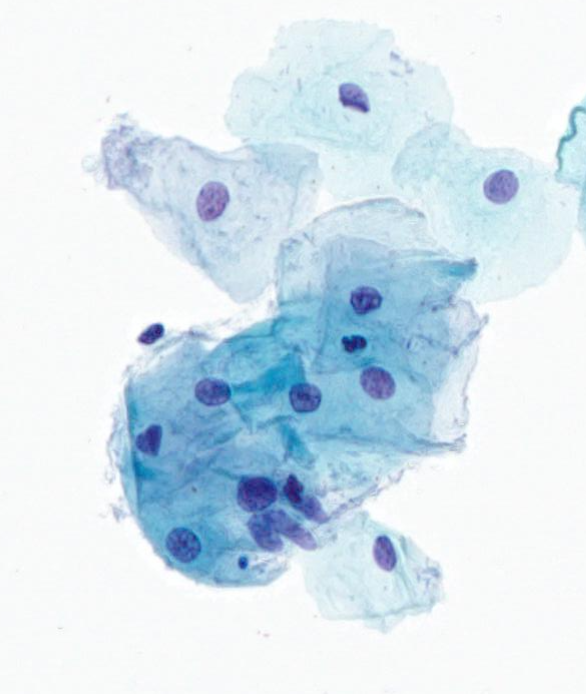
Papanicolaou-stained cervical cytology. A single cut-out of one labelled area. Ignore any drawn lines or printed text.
This shows intermediate squamous cell(s).